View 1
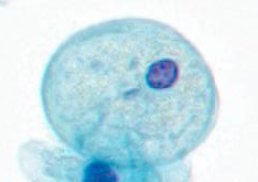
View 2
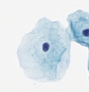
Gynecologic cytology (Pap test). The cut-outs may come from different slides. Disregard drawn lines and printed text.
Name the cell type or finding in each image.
View 1: intermediate squamous cell(s)
View 2: intermediate squamous cell(s)